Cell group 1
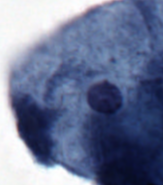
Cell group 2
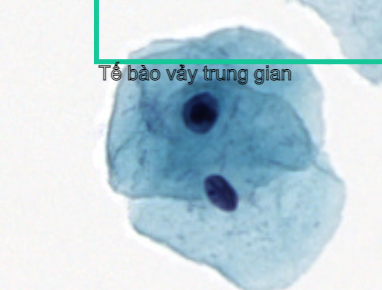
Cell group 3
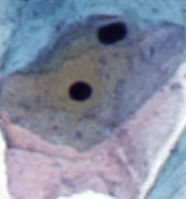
Pap test, light microscopy.
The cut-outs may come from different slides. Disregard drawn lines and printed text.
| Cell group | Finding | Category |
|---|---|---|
| 1 | intermediate squamous cell(s) | normal cellular component |
| 2 | intermediate squamous cell(s) | normal cellular component |
| 3 | superficial squamous cell(s) | normal cellular component |